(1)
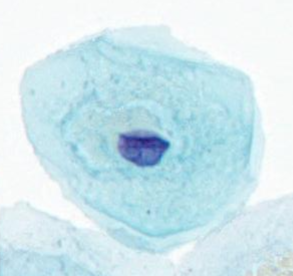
Cervical cytology, Papanicolaou stain.
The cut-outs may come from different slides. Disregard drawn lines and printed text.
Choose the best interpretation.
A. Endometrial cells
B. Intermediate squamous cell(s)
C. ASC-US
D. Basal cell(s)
B. Intermediate squamous cell(s)
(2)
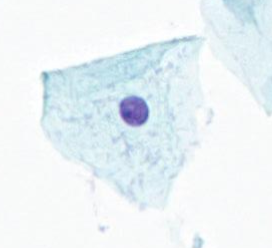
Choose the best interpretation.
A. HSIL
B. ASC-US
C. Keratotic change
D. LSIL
B. ASC-US
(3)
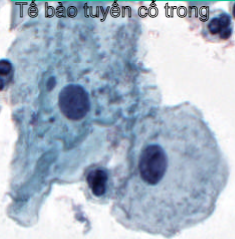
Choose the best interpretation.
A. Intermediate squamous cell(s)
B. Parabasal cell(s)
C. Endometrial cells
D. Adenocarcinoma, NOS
A. Intermediate squamous cell(s)